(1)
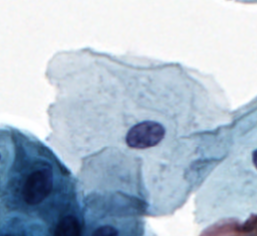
Cervical cytology, Papanicolaou stain.
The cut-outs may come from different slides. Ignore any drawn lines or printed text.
Read as intermediate squamous cell(s).
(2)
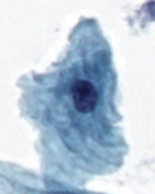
The finding here is intermediate squamous cell(s).
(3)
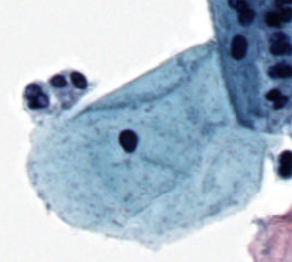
Interpretation: superficial squamous cell(s).
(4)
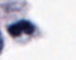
Read as neutrophil(s).